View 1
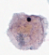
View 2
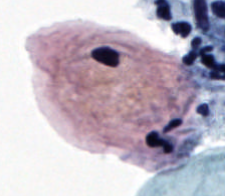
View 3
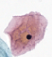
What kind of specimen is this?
Pap test, light microscopy.
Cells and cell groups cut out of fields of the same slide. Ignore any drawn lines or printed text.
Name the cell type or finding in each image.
View 1: superficial squamous cell(s)
View 2: superficial squamous cell(s)
View 3: superficial squamous cell(s)